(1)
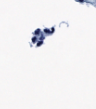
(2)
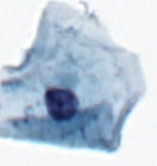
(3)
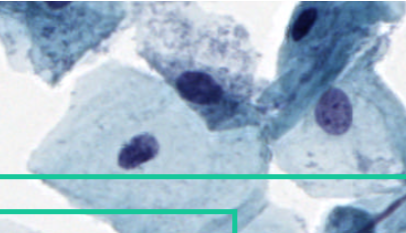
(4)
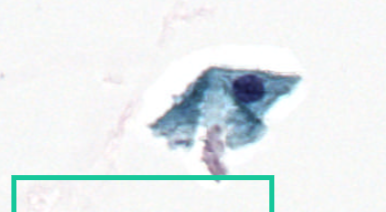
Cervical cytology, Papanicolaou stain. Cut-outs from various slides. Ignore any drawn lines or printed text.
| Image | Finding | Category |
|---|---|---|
| 1 | neutrophil(s) | - |
| 2 | intermediate squamous cell(s) | normal cellular component |
| 3 | intermediate squamous cell(s) | normal cellular component |
| 4 | intermediate squamous cell(s) | normal cellular component |